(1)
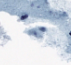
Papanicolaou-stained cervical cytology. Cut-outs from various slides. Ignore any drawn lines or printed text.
This shows Trichomonas vaginalis.
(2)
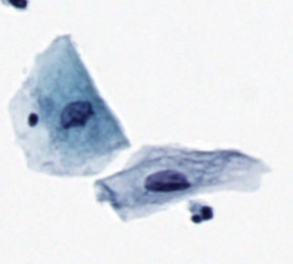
The finding here is intermediate squamous cell(s).
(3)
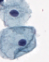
The finding here is intermediate squamous cell(s).
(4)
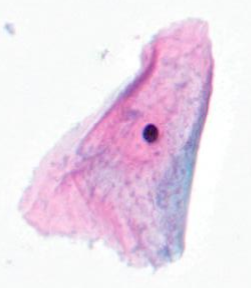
This shows superficial squamous cell(s).
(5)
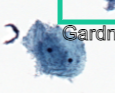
The finding here is Gardnerella vaginalis.